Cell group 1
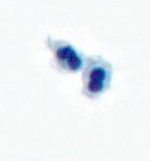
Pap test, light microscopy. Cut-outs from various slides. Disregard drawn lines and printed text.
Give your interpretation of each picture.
Neutrophil(s).
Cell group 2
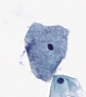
Gardnerella vaginalis. Category: organism.
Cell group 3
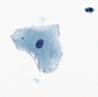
Intermediate squamous cell(s).
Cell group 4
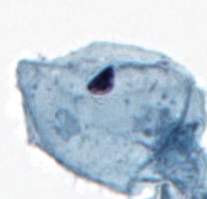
Seen here: superficial squamous cell(s) (category: normal cellular component).
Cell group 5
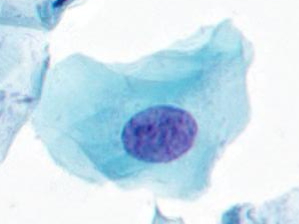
Interpretation: LSIL.
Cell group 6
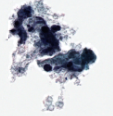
The finding here is HSIL.
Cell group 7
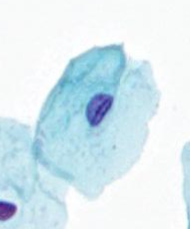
Intermediate squamous cell(s). Category: normal cellular component.
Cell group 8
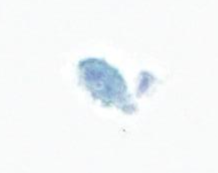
Trichomonas vaginalis.